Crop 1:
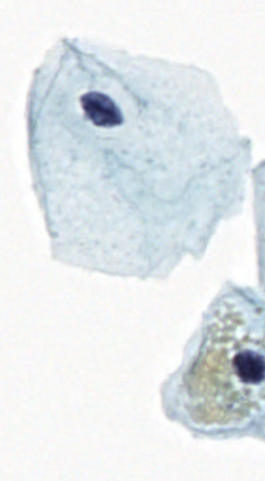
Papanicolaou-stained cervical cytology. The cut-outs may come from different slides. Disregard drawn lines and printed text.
Interpretation: intermediate squamous cell(s).
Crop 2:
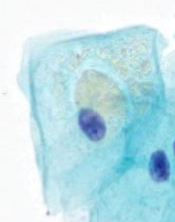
Intermediate squamous cell(s).
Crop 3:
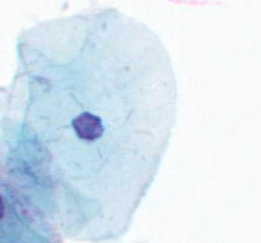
Interpretation: intermediate squamous cell(s).